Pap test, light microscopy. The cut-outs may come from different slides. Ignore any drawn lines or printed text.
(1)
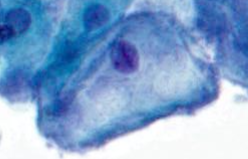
Seen here: Gardnerella vaginalis (shift in flora suggestive of bacterial vaginosis) (category: organism).
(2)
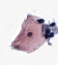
Superficial squamous cell(s).